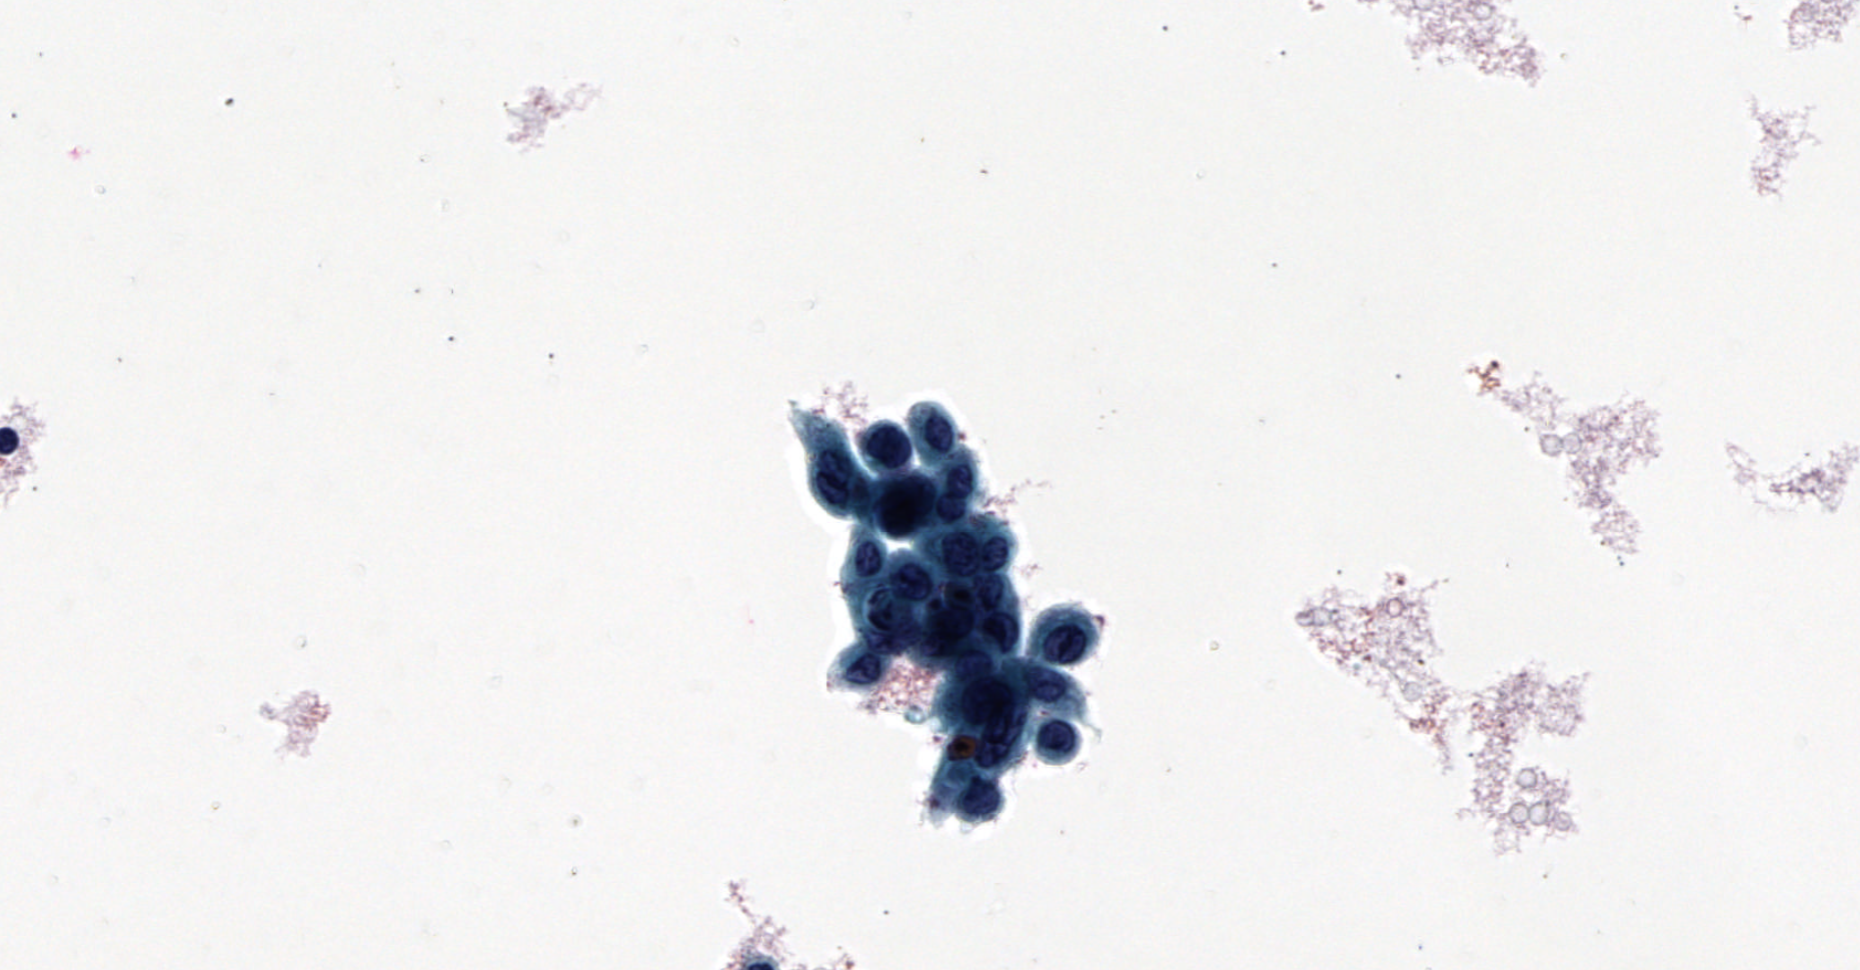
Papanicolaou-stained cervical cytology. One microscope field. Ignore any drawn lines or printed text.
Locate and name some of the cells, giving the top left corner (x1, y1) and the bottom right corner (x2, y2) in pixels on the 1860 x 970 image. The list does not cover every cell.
High-grade squamous intraepithelial lesion (HSIL) at x1=767, y1=398, x2=1016, y2=613
High-grade squamous intraepithelial lesion (HSIL) at x1=905, y1=633, x2=1120, y2=857